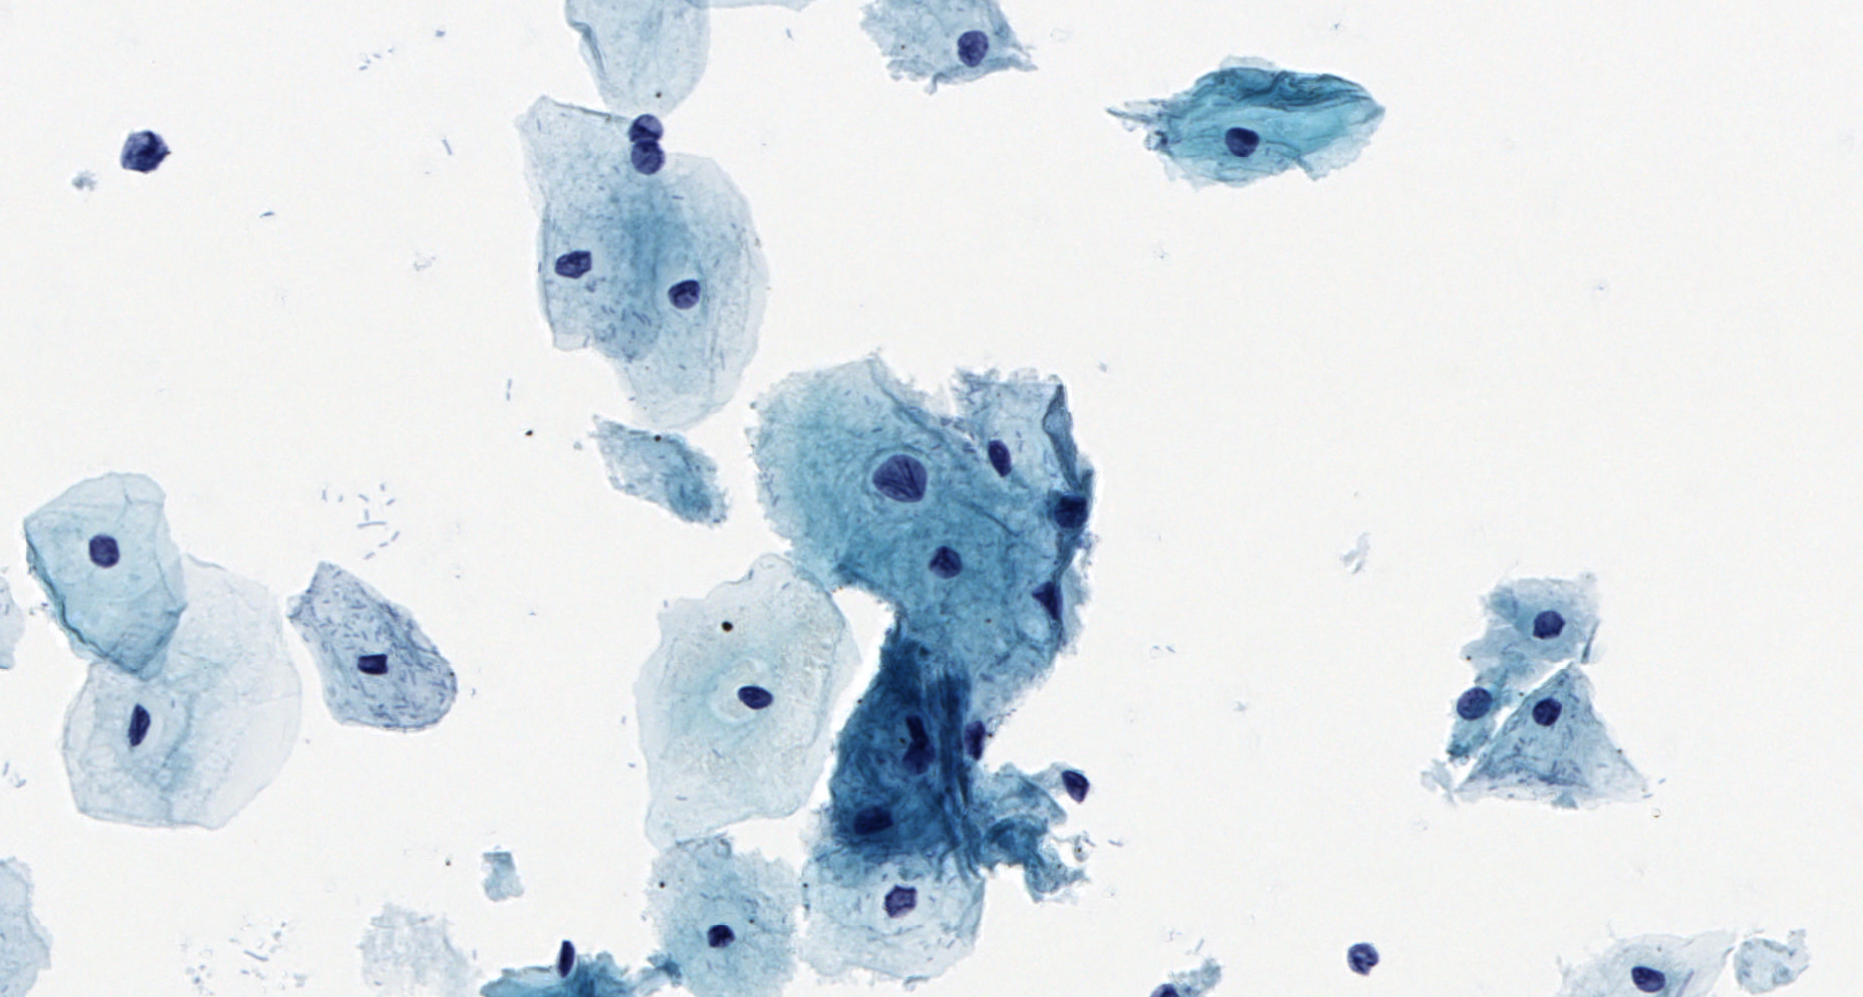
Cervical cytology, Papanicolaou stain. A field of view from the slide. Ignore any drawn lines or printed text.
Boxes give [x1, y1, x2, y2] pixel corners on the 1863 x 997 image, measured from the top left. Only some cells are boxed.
- [18, 453, 340, 850]: intermediate squamous cell(s)
- [592, 546, 891, 857]: intermediate squamous cell(s)